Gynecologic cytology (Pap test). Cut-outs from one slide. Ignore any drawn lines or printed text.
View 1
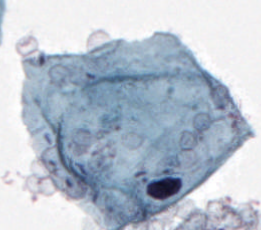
Seen here: intermediate squamous cell(s) (category: normal cellular component).
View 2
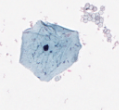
Interpretation: intermediate squamous cell(s).
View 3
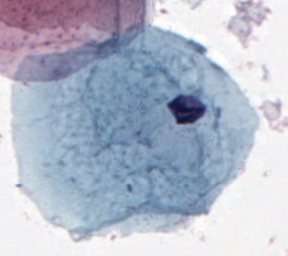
The finding here is intermediate squamous cell(s).
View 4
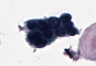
Interpretation: endometrial cells.
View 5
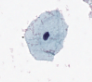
This shows intermediate squamous cell(s).
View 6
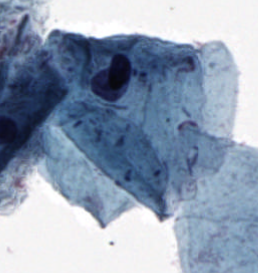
This shows intermediate squamous cell(s).